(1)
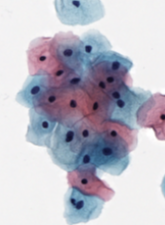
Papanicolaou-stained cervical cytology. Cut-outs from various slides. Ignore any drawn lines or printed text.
Finding: intermediate squamous cell(s)
Category: normal cellular component
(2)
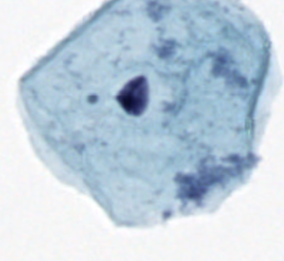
Finding: intermediate squamous cell(s)
Category: normal cellular component
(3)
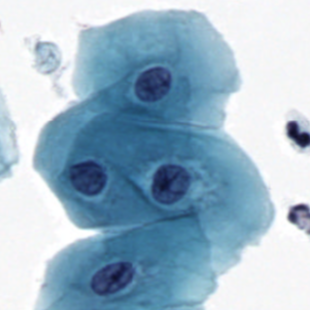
Finding: intermediate squamous cell(s)
Category: normal cellular component
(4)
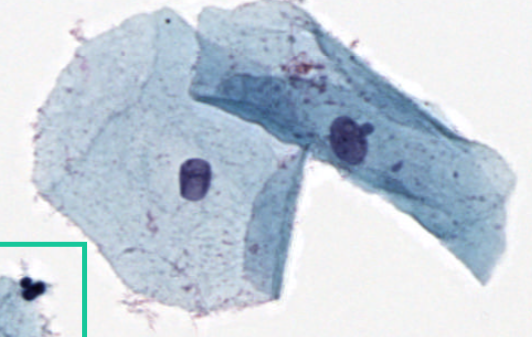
Finding: intermediate squamous cell(s)
Category: normal cellular component